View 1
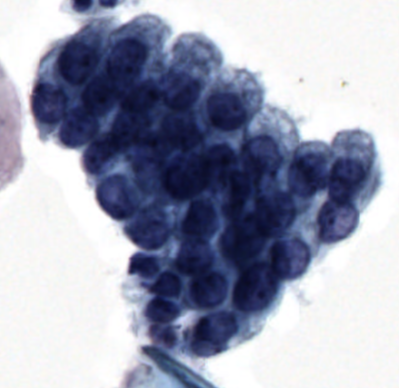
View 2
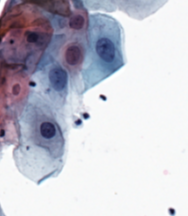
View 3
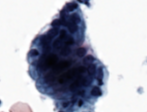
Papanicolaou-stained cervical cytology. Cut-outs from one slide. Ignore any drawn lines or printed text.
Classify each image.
View 1: endocervical cell(s)
View 2: ASC-US
View 3: endocervical cell(s)